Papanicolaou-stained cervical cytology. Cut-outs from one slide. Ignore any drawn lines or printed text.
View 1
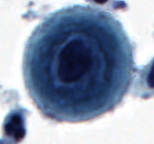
Finding: parabasal cell(s)
Category: normal cellular component
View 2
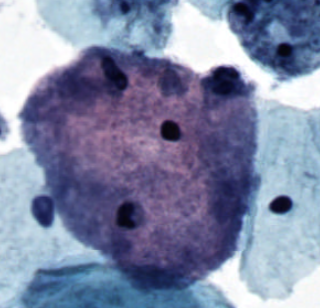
Finding: Gardnerella vaginalis (shift in flora suggestive of bacterial vaginosis)
Category: organism